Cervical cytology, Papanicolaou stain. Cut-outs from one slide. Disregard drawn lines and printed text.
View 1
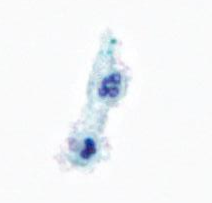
Finding: polymorphonuclear neutrophil(s)
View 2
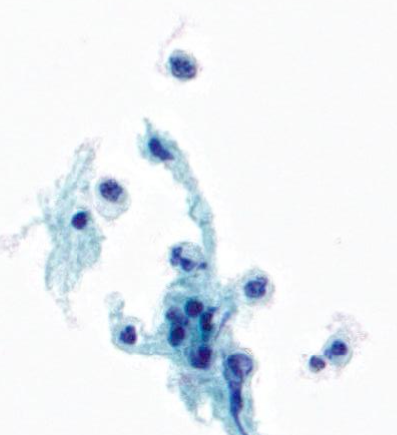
Finding: polymorphonuclear neutrophil(s)
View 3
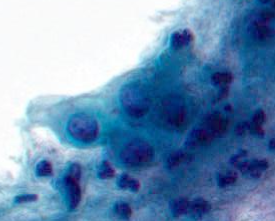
Finding: squamous metaplasia
Category: non-neoplastic finding